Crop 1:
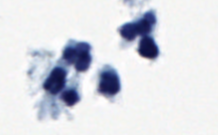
Cervical Pap test under the microscope.
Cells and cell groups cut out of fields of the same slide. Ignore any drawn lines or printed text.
{"finding": "neutrophil(s)"}
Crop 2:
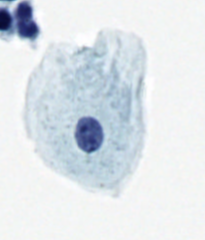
{"finding": "intermediate squamous cell(s)", "category": "normal cellular component"}
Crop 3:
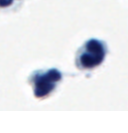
{"finding": "neutrophil(s)"}